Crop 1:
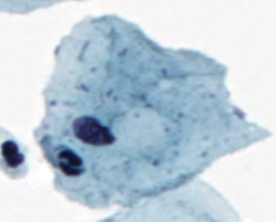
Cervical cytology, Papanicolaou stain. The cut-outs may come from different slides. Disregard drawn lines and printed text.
Finding: intermediate squamous cell(s)
Category: normal cellular component
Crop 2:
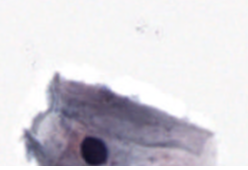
Finding: superficial squamous cell(s)
Category: normal cellular component
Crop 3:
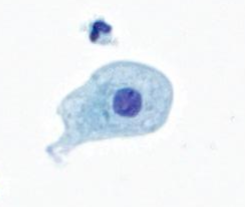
Finding: squamous metaplasia
Category: non-neoplastic finding
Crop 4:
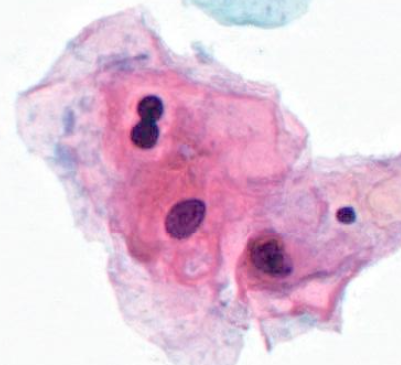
Finding: low-grade squamous intraepithelial lesion (LSIL)
Category: epithelial cell abnormality, squamous
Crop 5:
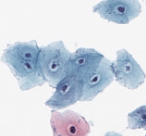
Finding: squamous cell(s) with a perinuclear halo
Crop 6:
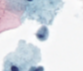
Finding: Trichomonas vaginalis
Category: organism